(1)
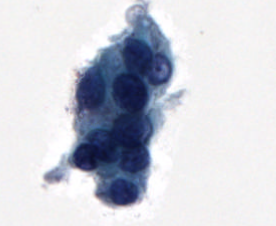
Cervical cytology, Papanicolaou stain.
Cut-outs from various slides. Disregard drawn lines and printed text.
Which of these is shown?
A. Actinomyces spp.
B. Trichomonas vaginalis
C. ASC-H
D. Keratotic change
C. ASC-H
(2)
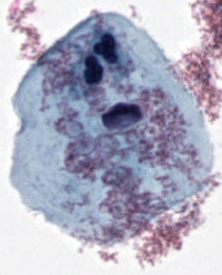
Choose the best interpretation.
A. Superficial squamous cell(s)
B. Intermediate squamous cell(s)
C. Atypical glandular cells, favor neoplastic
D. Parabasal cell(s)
B. Intermediate squamous cell(s)